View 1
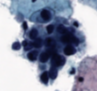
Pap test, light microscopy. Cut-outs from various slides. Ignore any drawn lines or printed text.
Adenocarcinoma in situ (AIS). Category: epithelial cell abnormality, glandular.
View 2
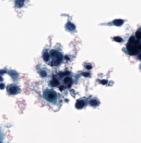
Interpretation: squamous cell carcinoma (SCC).
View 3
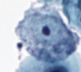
Gardnerella vaginalis. Category: organism.
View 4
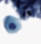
This shows squamous metaplasia.
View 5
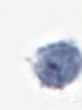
Interpretation: Trichomonas vaginalis.